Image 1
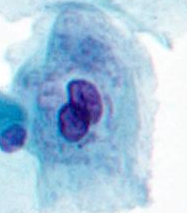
Gynecologic cytology (Pap test).
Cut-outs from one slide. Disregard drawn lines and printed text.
Read as ASC-US.
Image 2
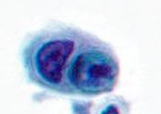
Interpretation: HSIL.
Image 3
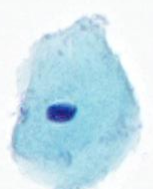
The finding here is intermediate squamous cell(s).
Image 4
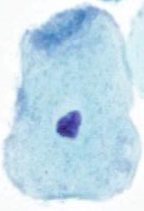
The finding here is superficial squamous cell(s).
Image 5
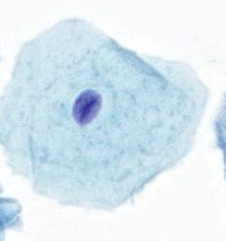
Read as intermediate squamous cell(s).
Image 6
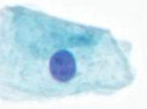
ASC-H.
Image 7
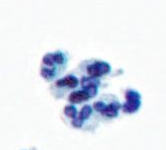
Read as neutrophil(s).
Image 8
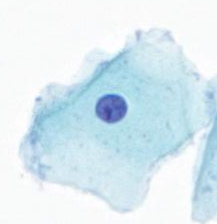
This shows intermediate squamous cell(s).